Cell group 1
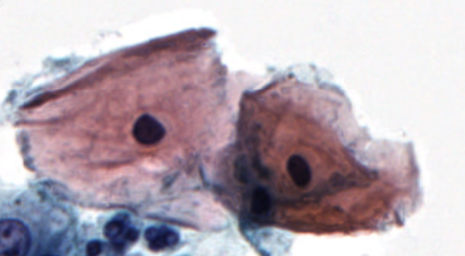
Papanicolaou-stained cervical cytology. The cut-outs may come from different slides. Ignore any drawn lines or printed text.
Finding: superficial squamous cell(s)
Category: normal cellular component
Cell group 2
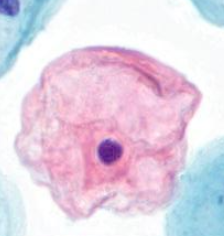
Finding: superficial squamous cell(s)
Category: normal cellular component
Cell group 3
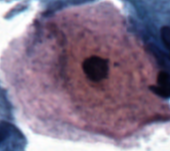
Finding: superficial squamous cell(s)
Category: normal cellular component
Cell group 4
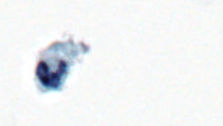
Finding: polymorphonuclear neutrophil(s)